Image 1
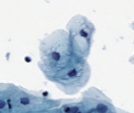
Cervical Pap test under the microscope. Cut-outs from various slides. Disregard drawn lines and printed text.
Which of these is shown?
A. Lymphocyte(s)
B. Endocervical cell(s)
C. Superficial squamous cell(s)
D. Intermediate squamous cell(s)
D. Intermediate squamous cell(s)
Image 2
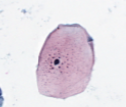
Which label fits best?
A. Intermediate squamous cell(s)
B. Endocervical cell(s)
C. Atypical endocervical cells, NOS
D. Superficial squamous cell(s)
D. Superficial squamous cell(s)